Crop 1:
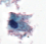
Cervical cytology, Papanicolaou stain.
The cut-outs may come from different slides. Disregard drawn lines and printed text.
Read as squamous metaplasia.
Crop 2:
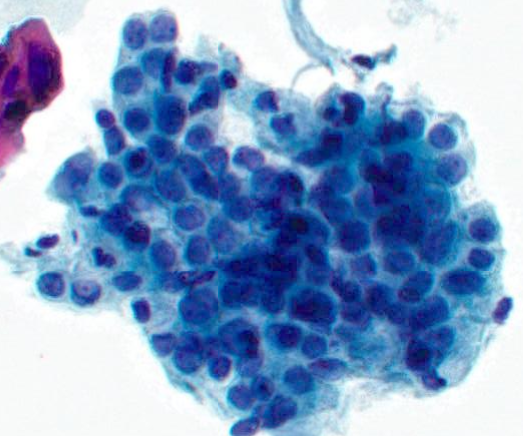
Read as atypical glandular cells, favor neoplastic.
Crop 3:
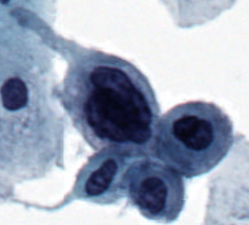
Interpretation: high-grade squamous intraepithelial lesion (HSIL).
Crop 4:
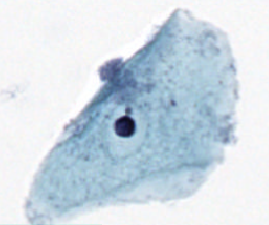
The finding here is intermediate squamous cell(s).
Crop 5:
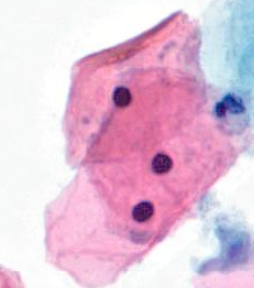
This shows superficial squamous cell(s).